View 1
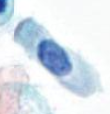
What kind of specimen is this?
Gynecologic cytology (Pap test).
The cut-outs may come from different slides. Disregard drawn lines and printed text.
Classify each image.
Read as tubal metaplasia.
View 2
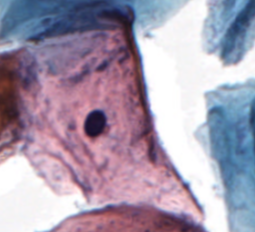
Superficial squamous cell(s). Category: normal cellular component.
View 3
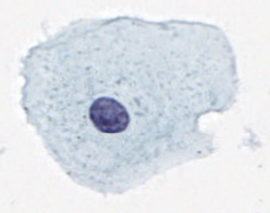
Seen here: intermediate squamous cell(s) (category: normal cellular component).
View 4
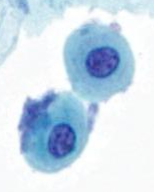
Seen here: squamous metaplasia (category: non-neoplastic finding).
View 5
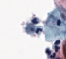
Trichomonas vaginalis.